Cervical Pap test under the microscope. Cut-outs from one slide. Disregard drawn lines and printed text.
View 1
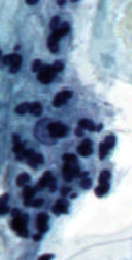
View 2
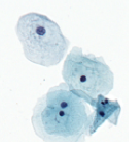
View 1: polymorphonuclear neutrophil(s)
View 2: intermediate squamous cell(s)